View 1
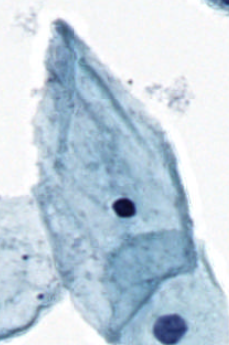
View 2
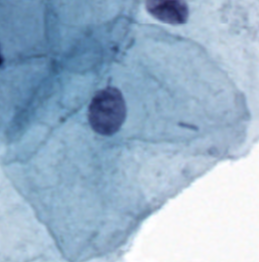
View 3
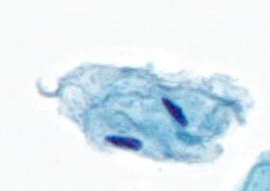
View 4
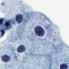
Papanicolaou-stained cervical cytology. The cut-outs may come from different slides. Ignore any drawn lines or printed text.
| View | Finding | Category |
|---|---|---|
| 1 | superficial squamous cell(s) | normal cellular component |
| 2 | intermediate squamous cell(s) | normal cellular component |
| 3 | superficial squamous cell(s) | normal cellular component |
| 4 | intermediate squamous cell(s) | normal cellular component |